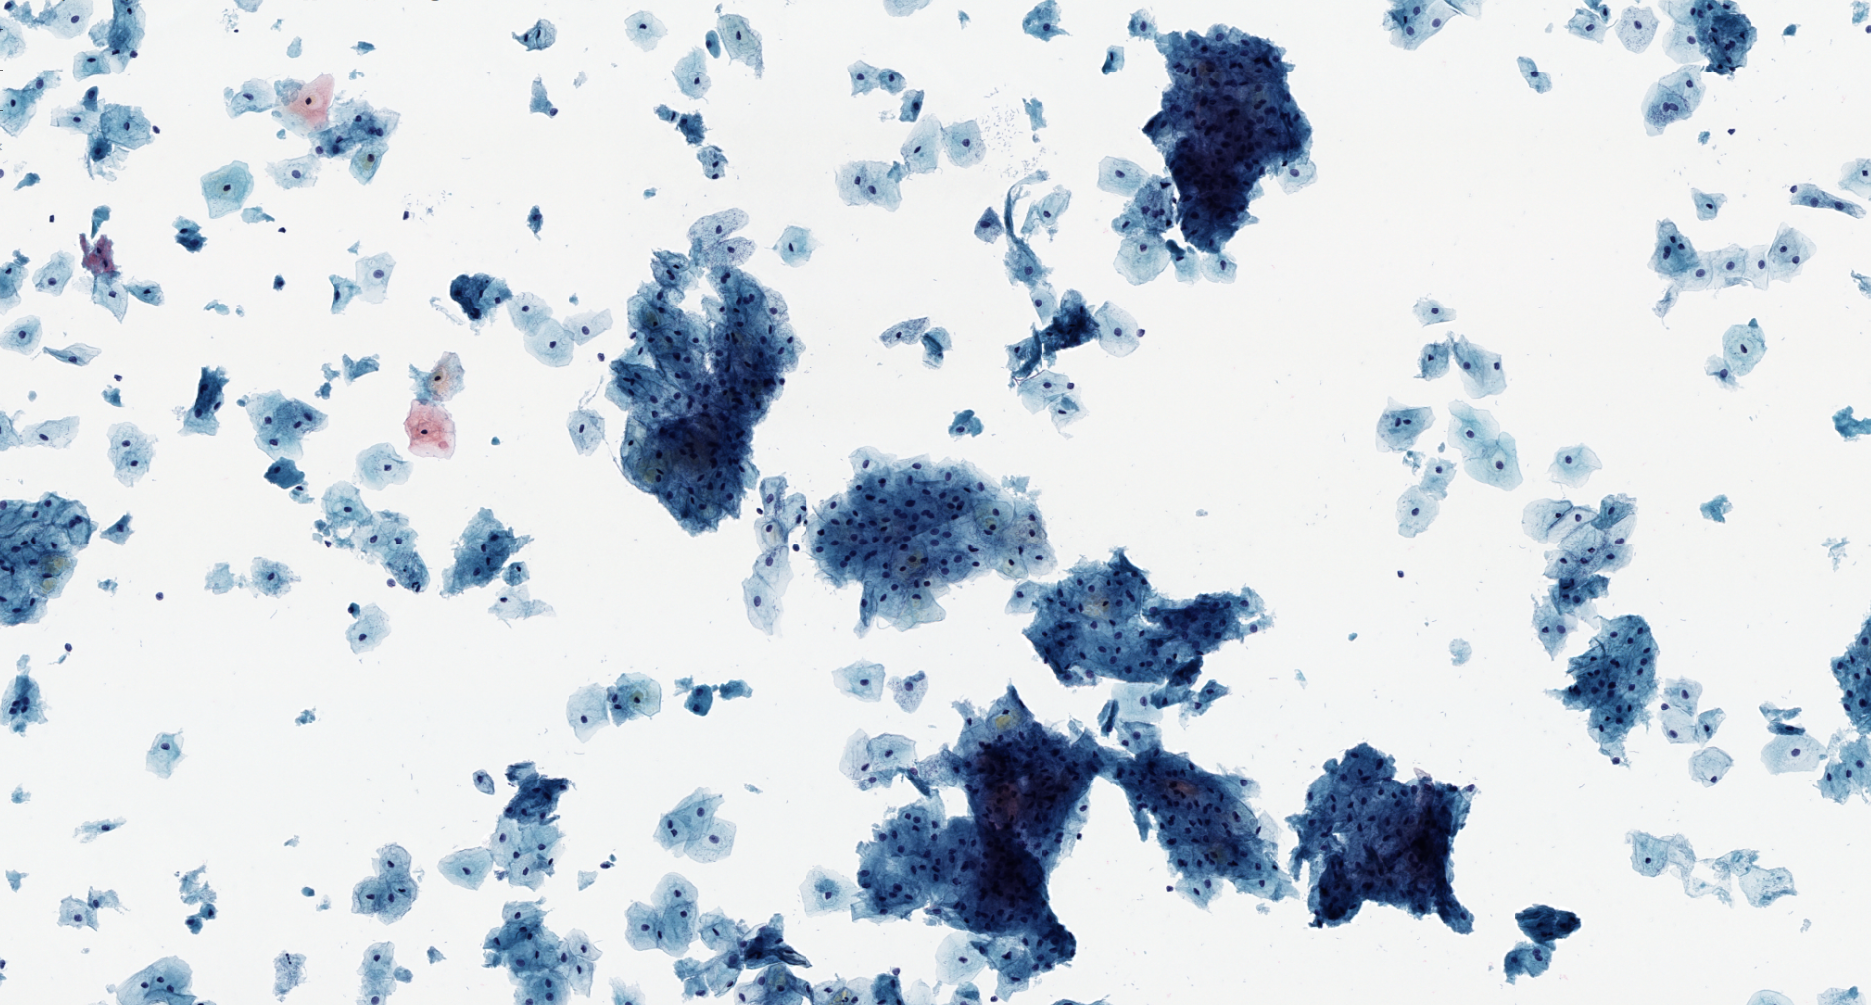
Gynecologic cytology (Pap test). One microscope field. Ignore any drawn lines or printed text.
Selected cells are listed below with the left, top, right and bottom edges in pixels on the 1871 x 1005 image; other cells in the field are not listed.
- left=377, top=371, right=479, bottom=473: superficial squamous cell(s)
- left=813, top=629, right=977, bottom=723: intermediate squamous cell(s)
- left=982, top=338, right=1077, bottom=414: Candida spp.
- left=1361, top=335, right=1541, bottom=549: intermediate squamous cell(s)